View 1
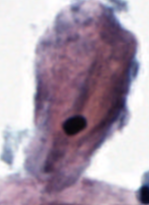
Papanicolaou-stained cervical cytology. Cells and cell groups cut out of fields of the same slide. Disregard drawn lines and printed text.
Seen here: superficial squamous cell(s) (category: normal cellular component).
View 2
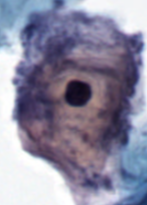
Interpretation: Gardnerella vaginalis (shift in flora suggestive of bacterial vaginosis).
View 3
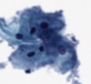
This shows Gardnerella vaginalis (shift in flora suggestive of bacterial vaginosis).